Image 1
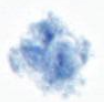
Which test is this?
Cervical cytology, Papanicolaou stain.
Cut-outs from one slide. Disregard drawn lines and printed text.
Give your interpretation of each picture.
Trichomonas vaginalis. Category: organism.
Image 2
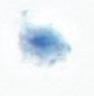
Trichomonas vaginalis.
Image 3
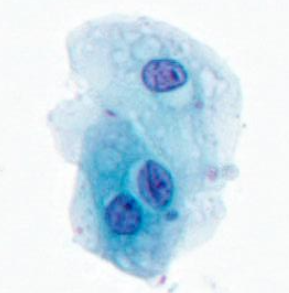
Intermediate squamous cell(s).
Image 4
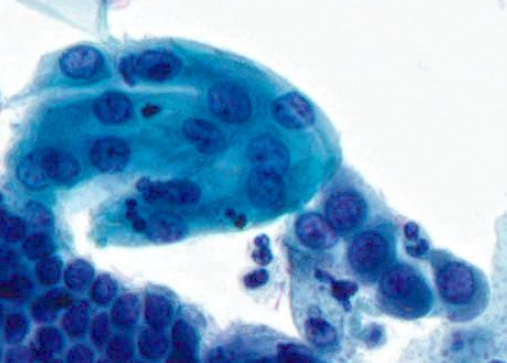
Squamous metaplasia.
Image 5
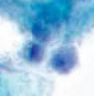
Seen here: Trichomonas vaginalis (category: organism).